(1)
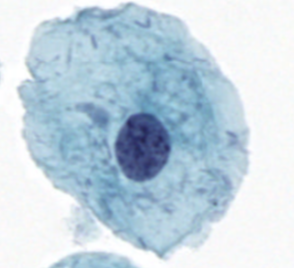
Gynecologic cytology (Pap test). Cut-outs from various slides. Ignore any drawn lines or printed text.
{"finding": "squamous cell(s) with repair", "category": "non-neoplastic finding"}
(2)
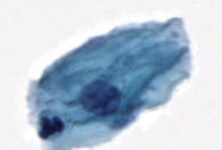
{"finding": "intermediate squamous cell(s)", "category": "normal cellular component"}
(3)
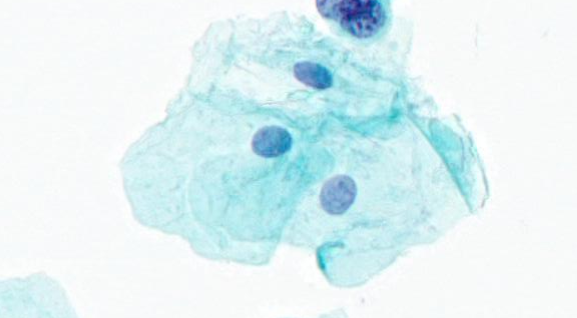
{"finding": "intermediate squamous cell(s)", "category": "normal cellular component"}